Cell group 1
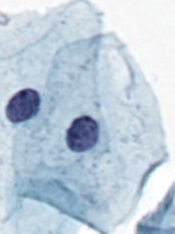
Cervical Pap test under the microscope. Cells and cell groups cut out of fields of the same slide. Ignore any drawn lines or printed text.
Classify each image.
Read as intermediate squamous cell(s).
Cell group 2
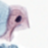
The finding here is superficial squamous cell(s).
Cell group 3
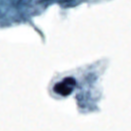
Interpretation: polymorphonuclear neutrophil(s).